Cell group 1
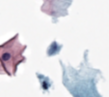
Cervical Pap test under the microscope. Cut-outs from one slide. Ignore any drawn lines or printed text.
Read as Trichomonas vaginalis.
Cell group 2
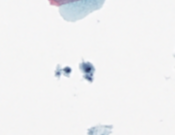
The finding here is Trichomonas vaginalis.
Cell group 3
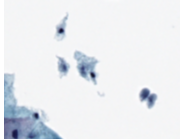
The finding here is Trichomonas vaginalis.
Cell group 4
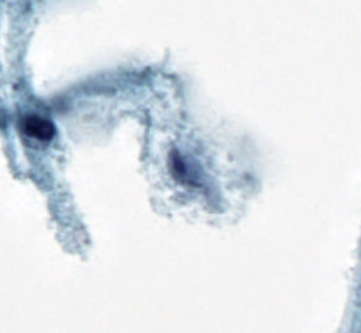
Interpretation: Trichomonas vaginalis.
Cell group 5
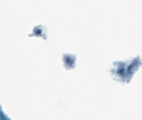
Seen here: Trichomonas vaginalis (category: organism).
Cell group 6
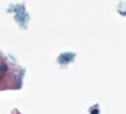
Trichomonas vaginalis.
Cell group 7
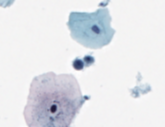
This shows Trichomonas vaginalis.
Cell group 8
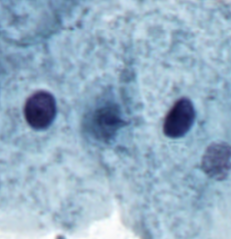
Seen here: Trichomonas vaginalis (category: organism).